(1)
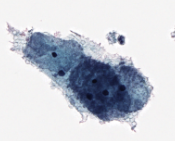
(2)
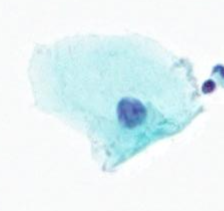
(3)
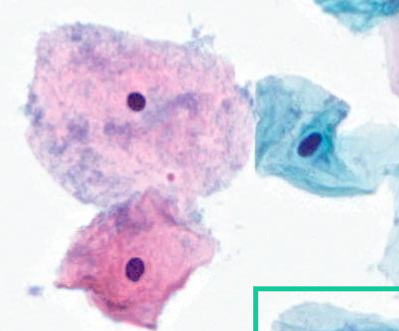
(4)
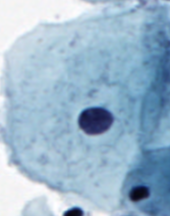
Pap test, light microscopy.
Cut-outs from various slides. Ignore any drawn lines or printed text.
Image 1: Gardnerella vaginalis (shift in flora suggestive of bacterial vaginosis)
Image 2: intermediate squamous cell(s)
Image 3: superficial squamous cell(s)
Image 4: intermediate squamous cell(s)